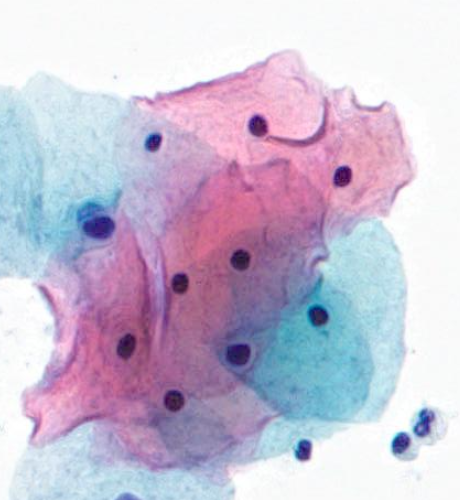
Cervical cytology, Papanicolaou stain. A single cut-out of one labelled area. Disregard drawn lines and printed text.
Superficial squamous cell(s). Category: normal cellular component.